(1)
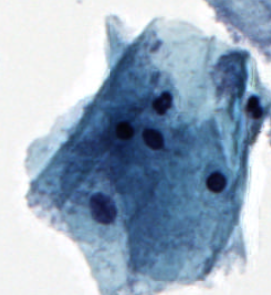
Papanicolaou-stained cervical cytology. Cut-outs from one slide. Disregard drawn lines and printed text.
Finding: intermediate squamous cell(s)
Category: normal cellular component
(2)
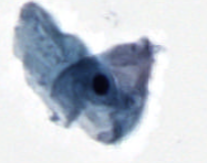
Finding: superficial squamous cell(s)
Category: normal cellular component
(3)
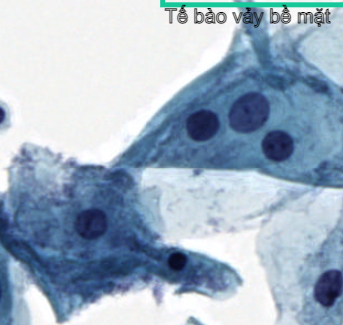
Finding: intermediate squamous cell(s)
Category: normal cellular component
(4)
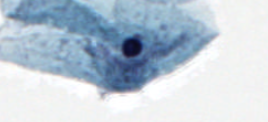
Finding: superficial squamous cell(s)
Category: normal cellular component